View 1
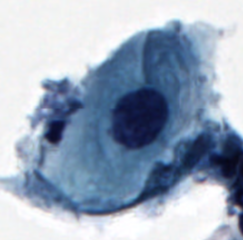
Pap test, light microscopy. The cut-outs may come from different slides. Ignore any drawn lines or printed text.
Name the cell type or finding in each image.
The finding here is parabasal cell(s).
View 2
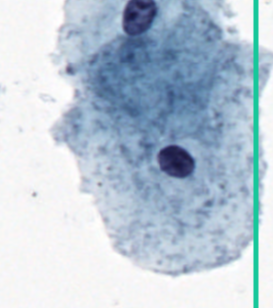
This shows intermediate squamous cell(s).
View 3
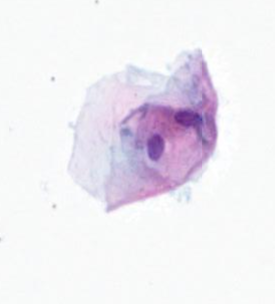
Superficial squamous cell(s).
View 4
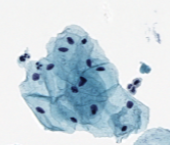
The finding here is intermediate squamous cell(s).
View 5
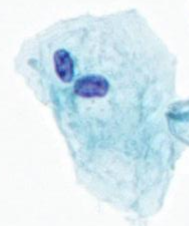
Intermediate squamous cell(s). Category: normal cellular component.